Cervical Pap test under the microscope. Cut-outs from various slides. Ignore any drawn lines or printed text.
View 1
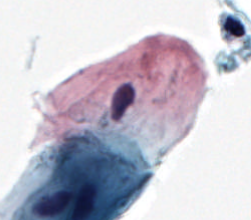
Finding: superficial squamous cell(s)
Category: normal cellular component
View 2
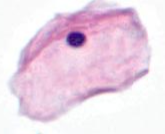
Finding: superficial squamous cell(s)
Category: normal cellular component
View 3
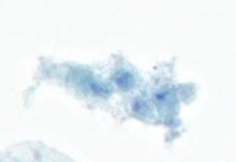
Finding: Trichomonas vaginalis
Category: organism
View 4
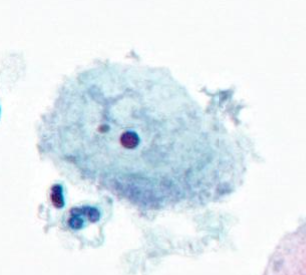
Finding: Gardnerella vaginalis
Category: organism
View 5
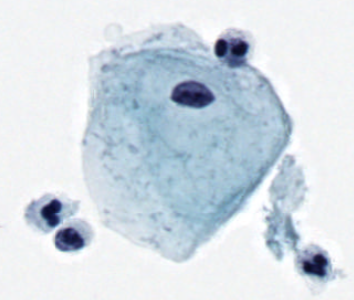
Finding: intermediate squamous cell(s)
Category: normal cellular component
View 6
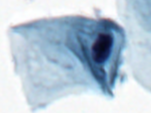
Finding: intermediate squamous cell(s)
Category: normal cellular component